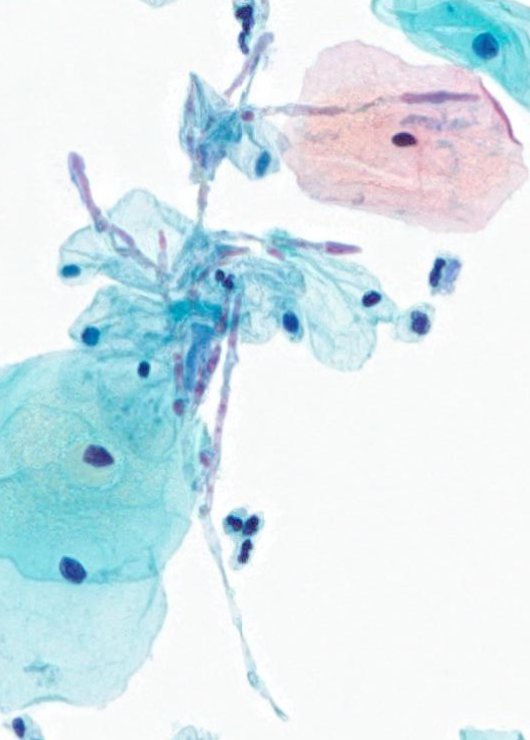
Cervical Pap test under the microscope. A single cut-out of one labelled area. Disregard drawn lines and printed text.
Fungal organisms morphologically consistent with Candida spp.